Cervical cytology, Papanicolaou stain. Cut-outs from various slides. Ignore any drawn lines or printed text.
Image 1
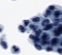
Interpretation: neutrophil(s).
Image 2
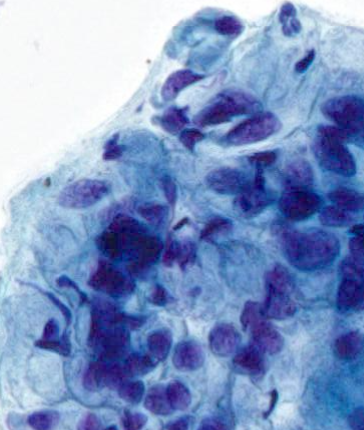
The finding here is endocervical glandular cell(s).
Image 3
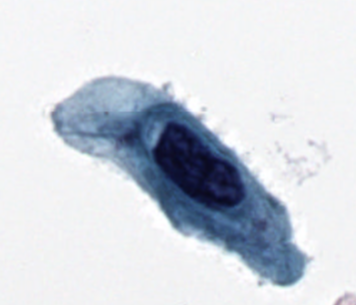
Read as atypical squamous cells, cannot exclude HSIL (ASC-H).